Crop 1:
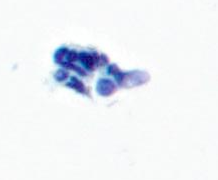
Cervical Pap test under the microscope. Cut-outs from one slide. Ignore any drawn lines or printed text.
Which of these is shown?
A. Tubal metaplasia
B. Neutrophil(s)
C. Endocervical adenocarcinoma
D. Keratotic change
B. Neutrophil(s)
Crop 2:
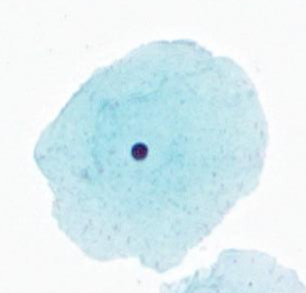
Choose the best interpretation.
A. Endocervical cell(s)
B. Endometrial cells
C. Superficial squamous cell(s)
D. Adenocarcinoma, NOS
C. Superficial squamous cell(s)